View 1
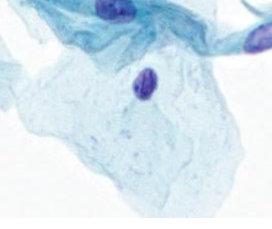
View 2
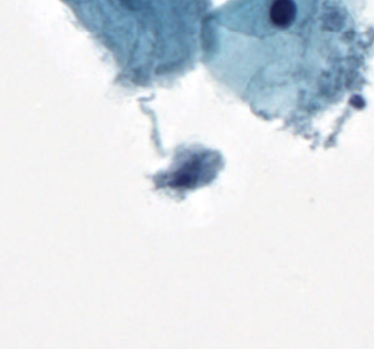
Gynecologic cytology (Pap test).
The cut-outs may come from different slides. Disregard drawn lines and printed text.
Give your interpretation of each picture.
View 1: low-grade squamous intraepithelial lesion (LSIL)
View 2: Trichomonas vaginalis